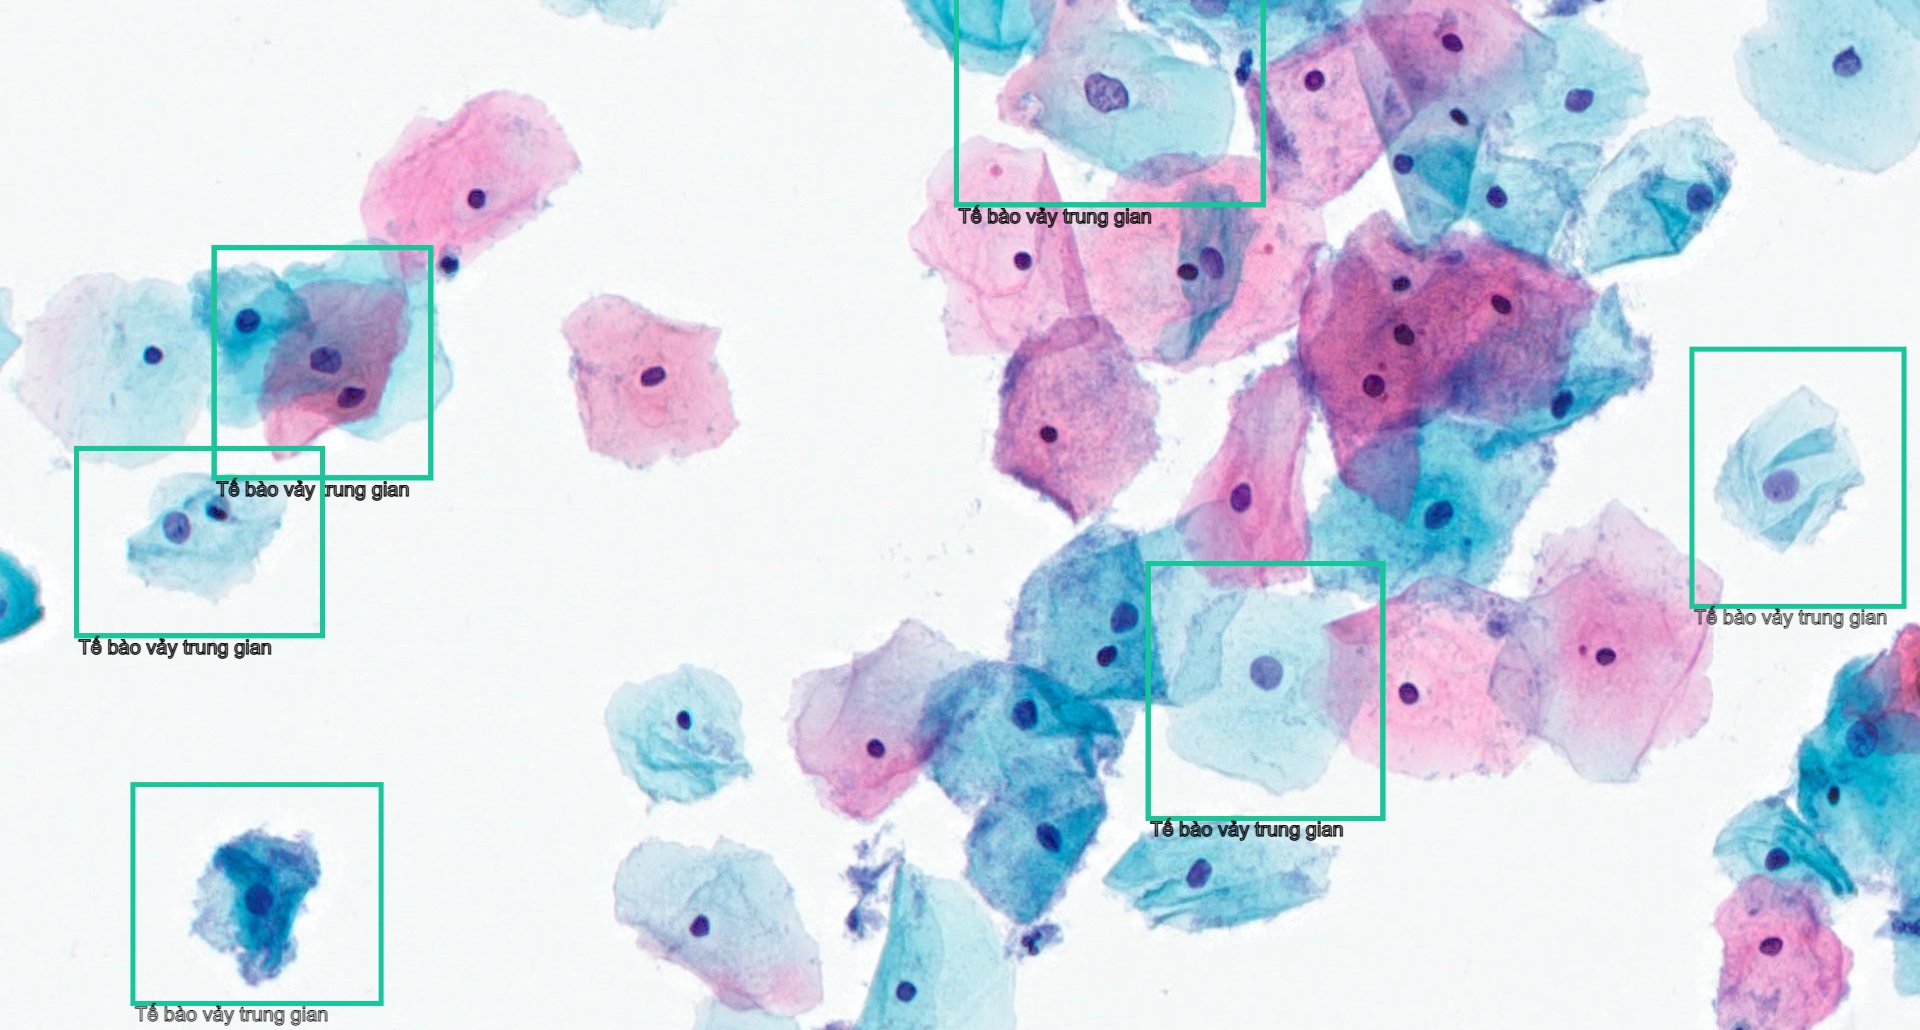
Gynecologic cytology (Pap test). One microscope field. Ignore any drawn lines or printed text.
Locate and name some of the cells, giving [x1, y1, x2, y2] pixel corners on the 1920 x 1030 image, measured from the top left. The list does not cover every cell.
1. Intermediate squamous cell(s): [77, 448, 322, 636]
2. Gardnerella vaginalis (shift in flora suggestive of bacterial vaginosis): [133, 785, 381, 1003]
3. Superficial squamous cell(s): [214, 248, 431, 478]
4. Superficial squamous cell(s): [322, 54, 602, 297]
5. Superficial squamous cell(s): [598, 638, 780, 827]
6. Intermediate squamous cell(s): [956, 0, 1263, 205]
7. Superficial squamous cell(s): [959, 284, 1169, 534]
8. Intermediate squamous cell(s): [1148, 564, 1383, 818]
9. Superficial squamous cell(s): [1277, 189, 1599, 480]
10. Superficial squamous cell(s): [1324, 500, 1746, 816]
11. Superficial squamous cell(s): [1687, 864, 1859, 1028]
12. Intermediate squamous cell(s): [1692, 349, 1904, 606]